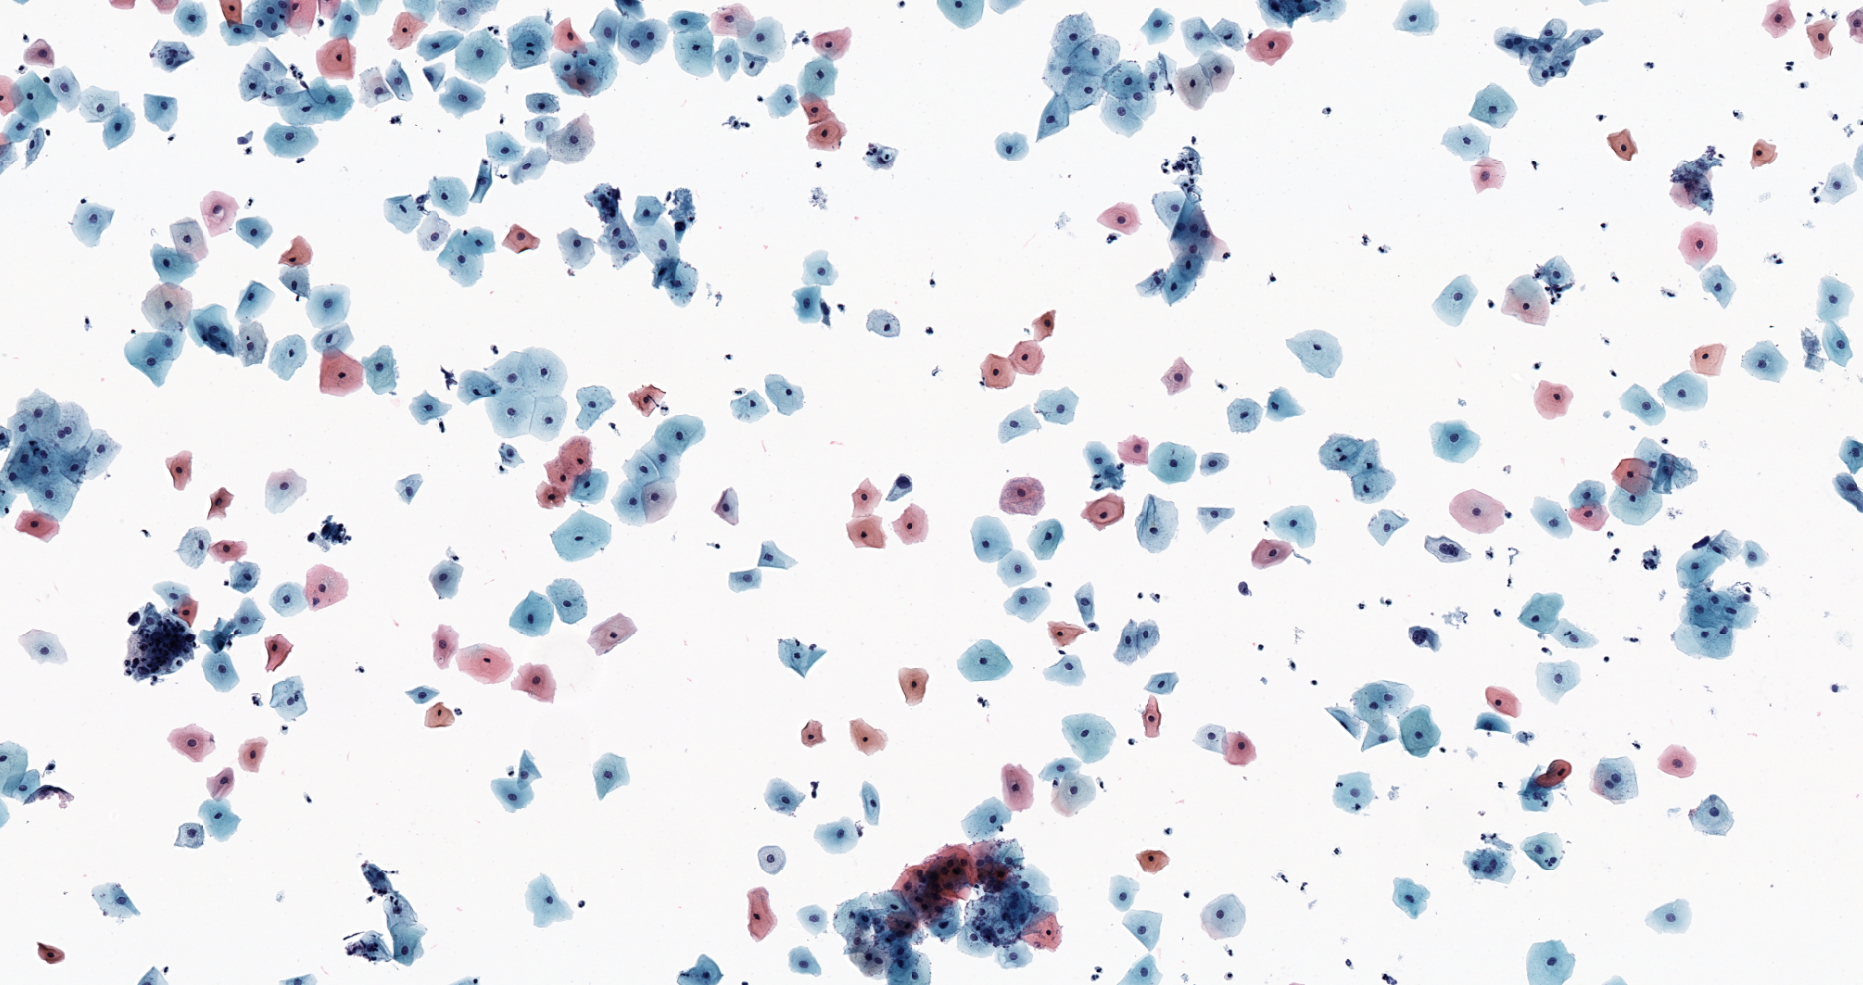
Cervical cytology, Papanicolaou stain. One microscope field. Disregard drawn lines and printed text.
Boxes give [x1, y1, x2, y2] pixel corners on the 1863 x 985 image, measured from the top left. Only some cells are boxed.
- [125, 602, 200, 693]: endocervical glandular cell(s)